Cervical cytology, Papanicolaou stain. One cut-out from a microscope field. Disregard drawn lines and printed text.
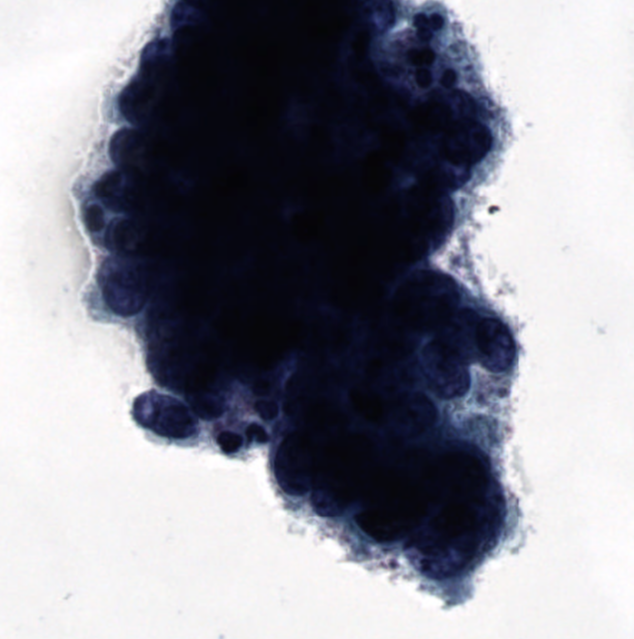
Adenocarcinoma in situ.